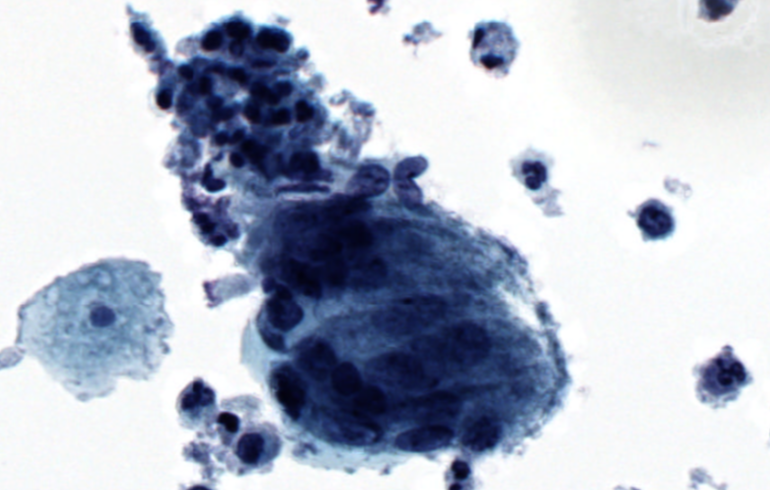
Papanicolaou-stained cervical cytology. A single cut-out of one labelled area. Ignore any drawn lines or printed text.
Endocervical cell(s). Category: normal cellular component.